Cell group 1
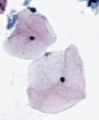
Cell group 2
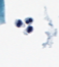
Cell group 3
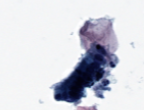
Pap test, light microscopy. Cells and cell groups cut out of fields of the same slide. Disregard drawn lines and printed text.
Cell group 1: superficial squamous cell(s)
Cell group 2: neutrophil(s)
Cell group 3: endocervical cell(s)